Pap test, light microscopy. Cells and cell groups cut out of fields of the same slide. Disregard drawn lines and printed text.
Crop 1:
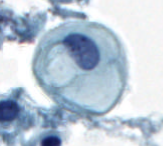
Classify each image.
Read as squamous cell(s) with a perinuclear halo.
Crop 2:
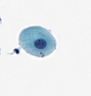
This shows parabasal cell(s).
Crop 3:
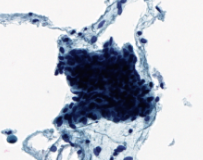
Read as parabasal cell(s).
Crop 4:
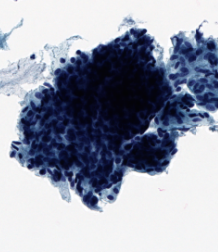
Read as parabasal cell(s).
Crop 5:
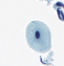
The finding here is intermediate squamous cell(s).
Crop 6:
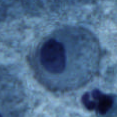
Seen here: parabasal cell(s) (category: normal cellular component).
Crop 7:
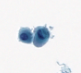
Seen here: parabasal cell(s) (category: normal cellular component).
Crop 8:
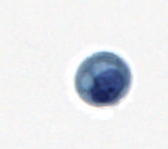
Read as parabasal cell(s).